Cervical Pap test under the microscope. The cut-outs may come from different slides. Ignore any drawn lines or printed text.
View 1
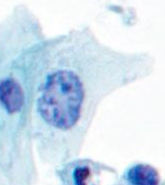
Finding: ASC-US
Category: epithelial cell abnormality, squamous
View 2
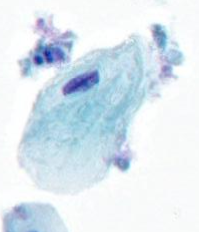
Finding: superficial squamous cell(s)
Category: normal cellular component
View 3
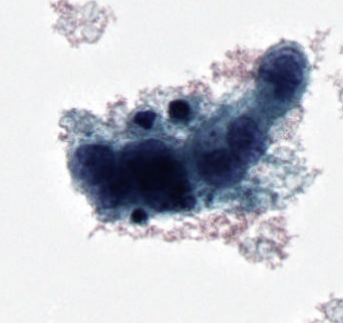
Finding: atypical glandular cells, not otherwise specified (AGC-NOS)
Category: epithelial cell abnormality, glandular
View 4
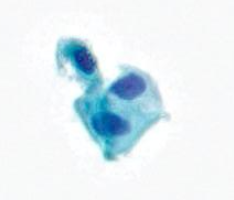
Finding: squamous metaplasia
Category: non-neoplastic finding